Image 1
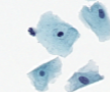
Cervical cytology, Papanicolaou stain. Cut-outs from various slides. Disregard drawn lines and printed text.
Finding: intermediate squamous cell(s)
Category: normal cellular component
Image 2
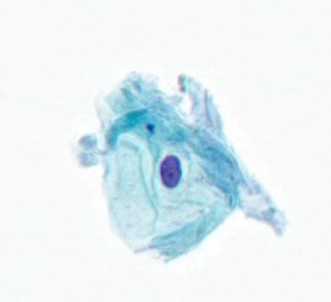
Finding: ASC-US
Category: epithelial cell abnormality, squamous
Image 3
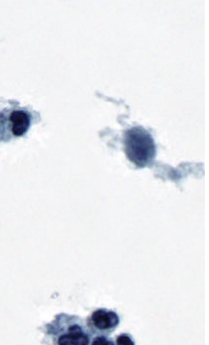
Finding: Trichomonas vaginalis
Category: organism